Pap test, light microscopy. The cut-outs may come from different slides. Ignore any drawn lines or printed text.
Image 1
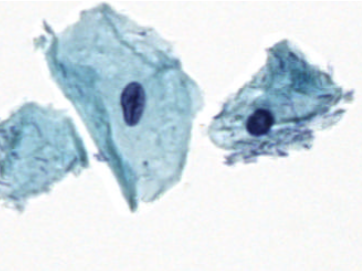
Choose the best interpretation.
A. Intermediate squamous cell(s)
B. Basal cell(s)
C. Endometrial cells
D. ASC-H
A. Intermediate squamous cell(s)
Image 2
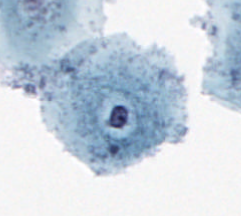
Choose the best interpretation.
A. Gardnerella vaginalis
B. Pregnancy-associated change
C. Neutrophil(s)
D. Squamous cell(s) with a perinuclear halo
D. Squamous cell(s) with a perinuclear halo
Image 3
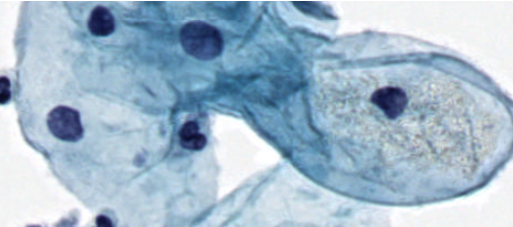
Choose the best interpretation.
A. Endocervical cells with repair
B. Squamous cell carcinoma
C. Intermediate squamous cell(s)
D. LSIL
C. Intermediate squamous cell(s)